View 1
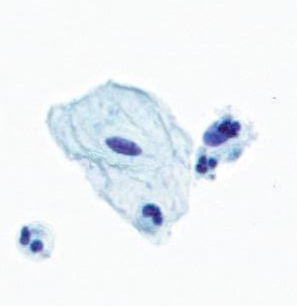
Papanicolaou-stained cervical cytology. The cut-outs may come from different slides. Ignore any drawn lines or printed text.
Seen here: superficial squamous cell(s) (category: normal cellular component).
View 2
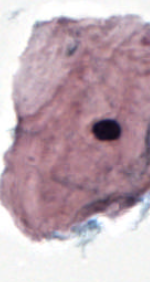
Superficial squamous cell(s). Category: normal cellular component.
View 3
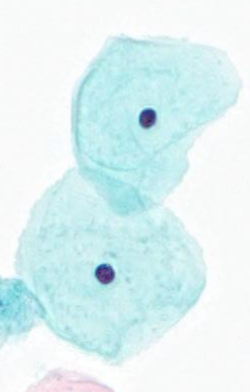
Superficial squamous cell(s). Category: normal cellular component.
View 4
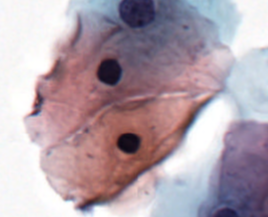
This shows superficial squamous cell(s).
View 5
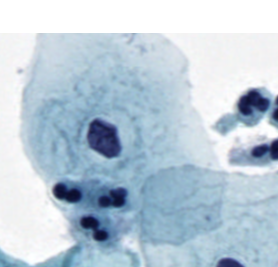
Intermediate squamous cell(s). Category: normal cellular component.